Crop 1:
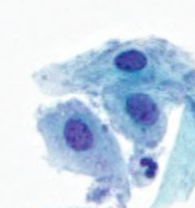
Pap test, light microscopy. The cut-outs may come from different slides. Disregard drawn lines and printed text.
{"finding": "squamous metaplasia", "category": "non-neoplastic finding"}
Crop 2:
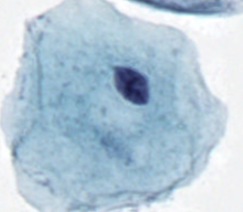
{"finding": "intermediate squamous cell(s)", "category": "normal cellular component"}
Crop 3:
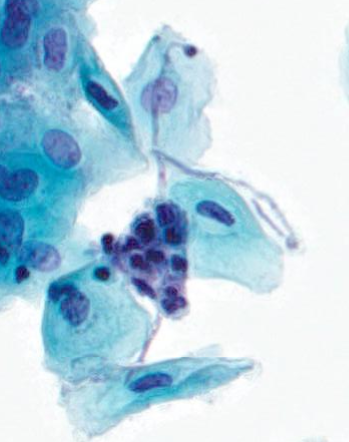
{"finding": "Candida spp.", "category": "organism"}
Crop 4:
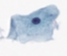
{"finding": "intermediate squamous cell(s)", "category": "normal cellular component"}